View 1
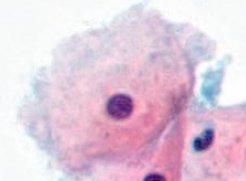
Cervical Pap test under the microscope.
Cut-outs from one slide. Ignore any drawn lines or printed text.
Intermediate squamous cell(s). Category: normal cellular component.
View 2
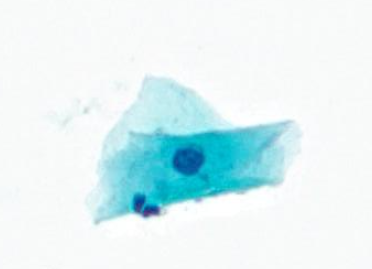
The finding here is intermediate squamous cell(s).
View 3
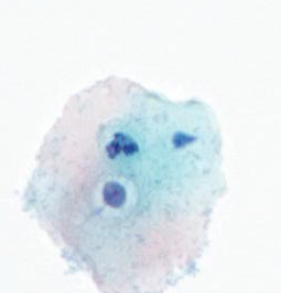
Superficial squamous cell(s).
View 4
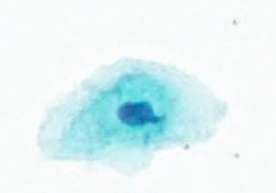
Interpretation: atypical squamous cells of undetermined significance (ASC-US).
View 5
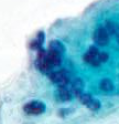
Interpretation: polymorphonuclear neutrophil(s).